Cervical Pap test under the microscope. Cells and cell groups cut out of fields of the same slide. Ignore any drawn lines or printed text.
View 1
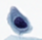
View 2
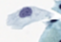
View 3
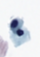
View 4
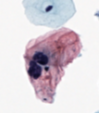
View 1: high-grade squamous intraepithelial lesion (HSIL)
View 2: ASC-US
View 3: ASC-H
View 4: ASC-US